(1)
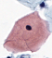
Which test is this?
Gynecologic cytology (Pap test).
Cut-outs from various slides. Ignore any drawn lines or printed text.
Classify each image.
Superficial squamous cell(s). Category: normal cellular component.
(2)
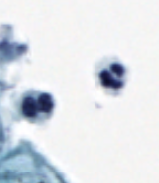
Interpretation: neutrophil(s).
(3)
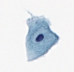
Intermediate squamous cell(s).
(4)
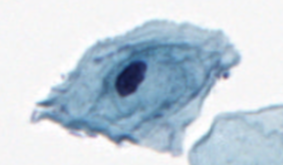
Read as intermediate squamous cell(s).
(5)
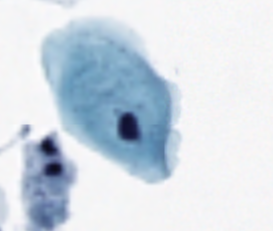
Superficial squamous cell(s). Category: normal cellular component.
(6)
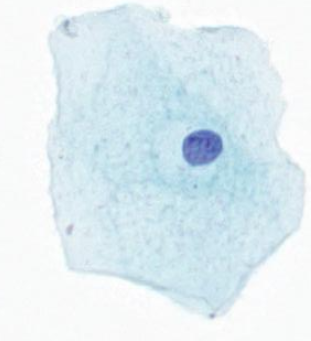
Intermediate squamous cell(s).